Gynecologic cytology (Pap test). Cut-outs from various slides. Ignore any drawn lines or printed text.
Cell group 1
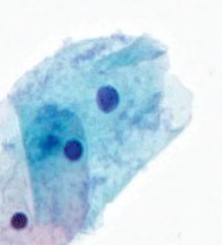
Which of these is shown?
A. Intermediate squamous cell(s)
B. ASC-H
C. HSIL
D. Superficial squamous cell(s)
A. Intermediate squamous cell(s)
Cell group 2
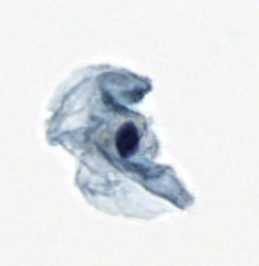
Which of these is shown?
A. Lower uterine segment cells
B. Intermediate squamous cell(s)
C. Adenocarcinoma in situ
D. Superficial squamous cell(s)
B. Intermediate squamous cell(s)